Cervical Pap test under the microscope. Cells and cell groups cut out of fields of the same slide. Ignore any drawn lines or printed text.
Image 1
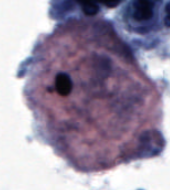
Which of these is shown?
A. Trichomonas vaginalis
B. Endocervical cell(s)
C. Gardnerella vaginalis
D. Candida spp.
C. Gardnerella vaginalis
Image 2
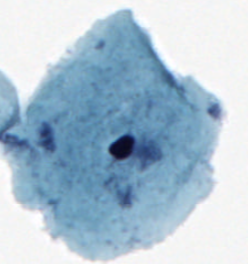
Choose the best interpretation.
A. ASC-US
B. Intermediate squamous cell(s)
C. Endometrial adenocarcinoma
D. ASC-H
B. Intermediate squamous cell(s)